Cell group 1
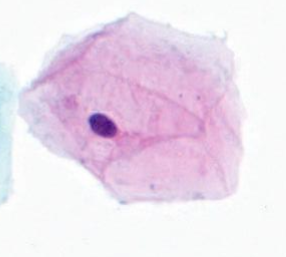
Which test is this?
Cervical cytology, Papanicolaou stain.
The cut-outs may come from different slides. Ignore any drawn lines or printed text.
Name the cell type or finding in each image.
Superficial squamous cell(s).
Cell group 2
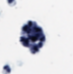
Read as endocervical cell(s).
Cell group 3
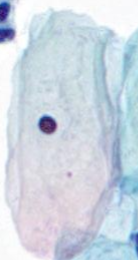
This shows superficial squamous cell(s).
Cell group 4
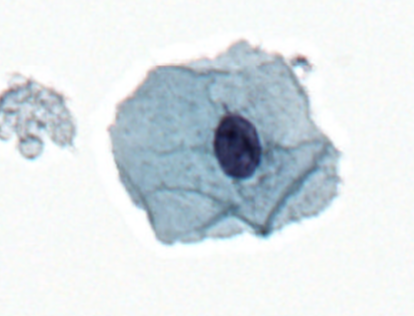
Seen here: intermediate squamous cell(s) (category: normal cellular component).
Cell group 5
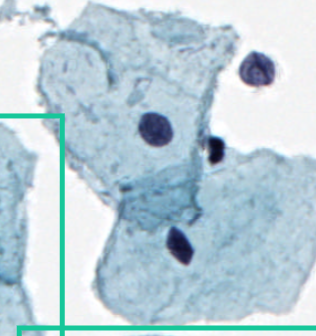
Seen here: intermediate squamous cell(s) (category: normal cellular component).